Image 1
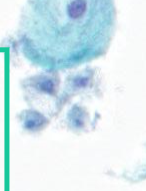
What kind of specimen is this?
Gynecologic cytology (Pap test).
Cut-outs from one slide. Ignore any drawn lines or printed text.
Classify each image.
The finding here is Trichomonas vaginalis.
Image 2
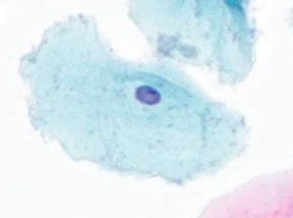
The finding here is superficial squamous cell(s).
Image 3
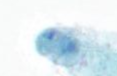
The finding here is Trichomonas vaginalis.
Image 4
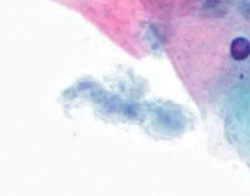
Read as Trichomonas vaginalis.
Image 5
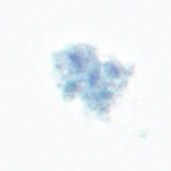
Read as Trichomonas vaginalis.